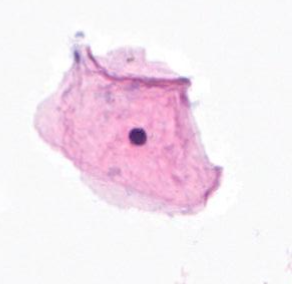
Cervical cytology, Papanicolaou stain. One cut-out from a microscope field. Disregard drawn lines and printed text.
Superficial squamous cell(s). Category: normal cellular component.